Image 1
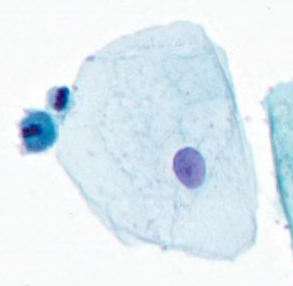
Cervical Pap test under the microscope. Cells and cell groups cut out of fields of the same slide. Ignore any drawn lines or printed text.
Intermediate squamous cell(s). Category: normal cellular component.
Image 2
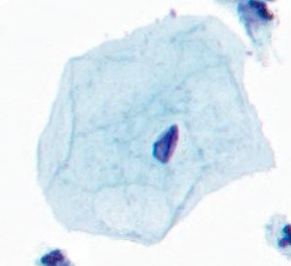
Interpretation: intermediate squamous cell(s).
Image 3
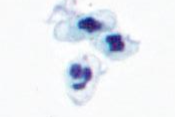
The finding here is neutrophil(s).
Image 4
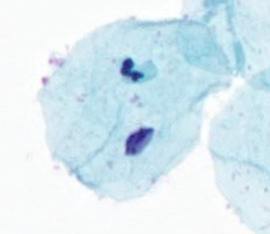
Intermediate squamous cell(s).
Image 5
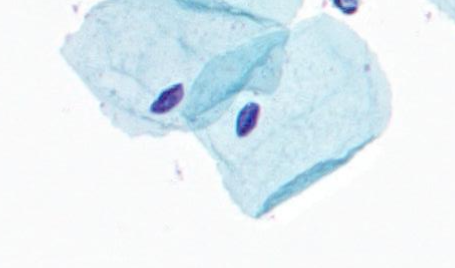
The finding here is intermediate squamous cell(s).